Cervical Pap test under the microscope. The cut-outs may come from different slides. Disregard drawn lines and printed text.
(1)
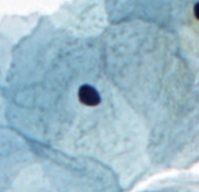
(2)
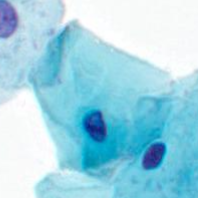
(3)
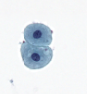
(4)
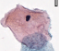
{"image_1": "superficial squamous cell(s)", "image_2": "intermediate squamous cell(s)", "image_3": "parabasal cell(s)", "image_4": "superficial squamous cell(s)"}